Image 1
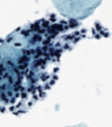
Pap test, light microscopy.
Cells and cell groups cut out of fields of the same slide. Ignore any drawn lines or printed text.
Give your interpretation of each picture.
Polymorphonuclear neutrophil(s).
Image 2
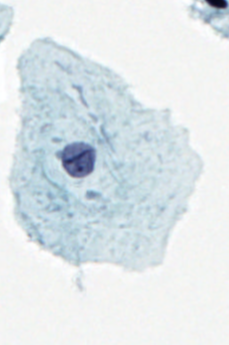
The finding here is intermediate squamous cell(s).